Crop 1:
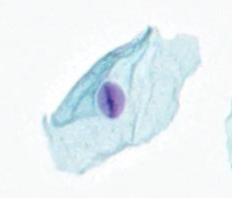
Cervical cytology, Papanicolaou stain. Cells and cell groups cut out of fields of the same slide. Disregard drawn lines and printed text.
Finding: intermediate squamous cell(s)
Category: normal cellular component
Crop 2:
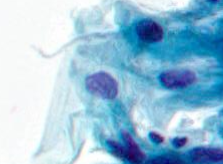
Finding: intermediate squamous cell(s)
Category: normal cellular component
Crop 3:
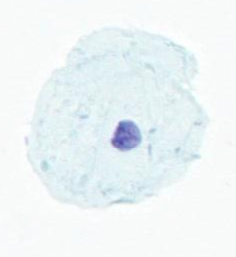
Finding: intermediate squamous cell(s)
Category: normal cellular component
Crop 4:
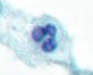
Finding: neutrophil(s)
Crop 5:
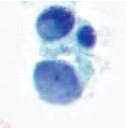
Finding: atypical glandular cells, favor neoplastic
Category: epithelial cell abnormality, glandular